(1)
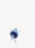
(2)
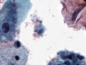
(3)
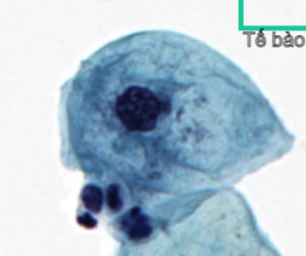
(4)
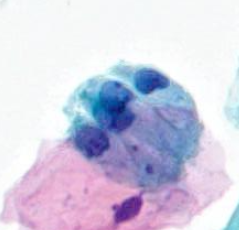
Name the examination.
Cervical Pap test under the microscope.
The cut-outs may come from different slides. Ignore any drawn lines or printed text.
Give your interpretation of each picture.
Image 1: polymorphonuclear neutrophil(s)
Image 2: Trichomonas vaginalis
Image 3: ASC-US
Image 4: endocervical cell(s)